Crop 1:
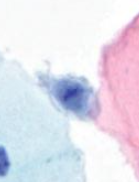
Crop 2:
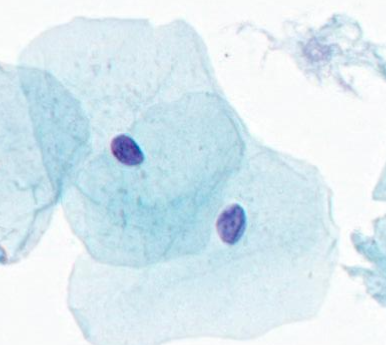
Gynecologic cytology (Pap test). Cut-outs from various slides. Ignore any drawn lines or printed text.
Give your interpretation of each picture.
Crop 1: Trichomonas vaginalis
Crop 2: intermediate squamous cell(s)